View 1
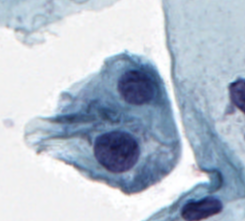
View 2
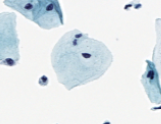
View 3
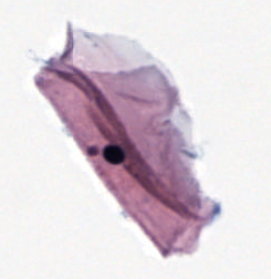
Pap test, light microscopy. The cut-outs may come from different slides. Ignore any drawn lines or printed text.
View 1: squamous metaplasia
View 2: superficial squamous cell(s)
View 3: superficial squamous cell(s)